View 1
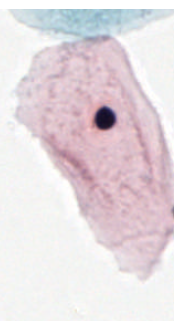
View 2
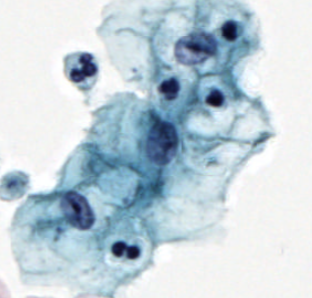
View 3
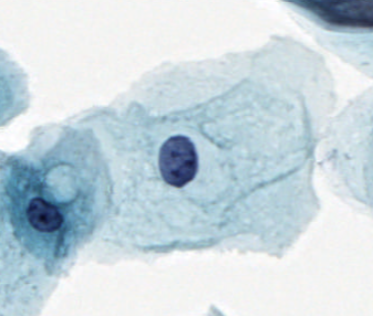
Gynecologic cytology (Pap test).
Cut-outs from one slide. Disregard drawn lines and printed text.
View 1: superficial squamous cell(s)
View 2: squamous cell(s) with repair
View 3: intermediate squamous cell(s)